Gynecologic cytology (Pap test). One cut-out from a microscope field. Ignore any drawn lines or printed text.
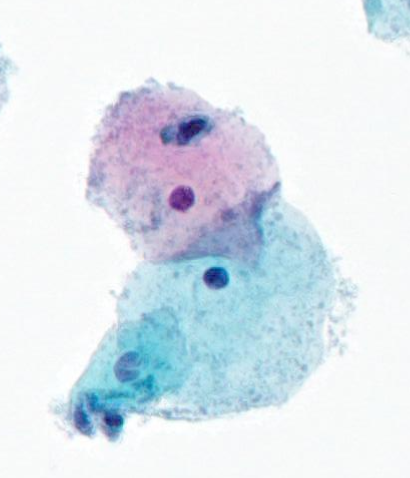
Finding: superficial squamous cell(s)
Category: normal cellular component